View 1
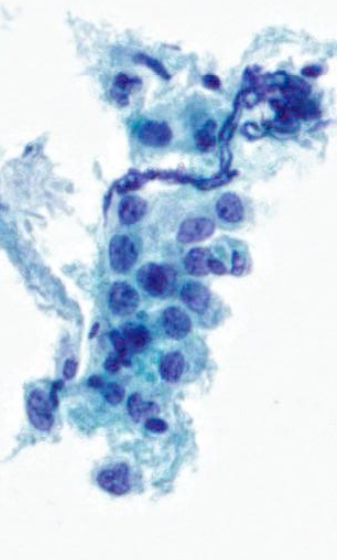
Gynecologic cytology (Pap test).
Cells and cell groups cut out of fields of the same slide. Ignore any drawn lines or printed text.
Finding: parabasal cell(s)
Category: normal cellular component
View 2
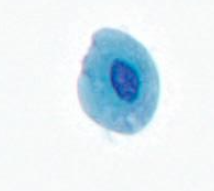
Finding: squamous metaplasia
Category: non-neoplastic finding
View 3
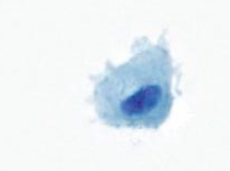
Finding: parabasal cell(s)
Category: normal cellular component
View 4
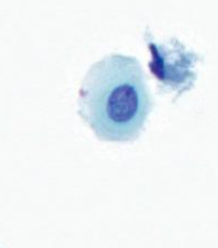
Finding: parabasal cell(s)
Category: normal cellular component